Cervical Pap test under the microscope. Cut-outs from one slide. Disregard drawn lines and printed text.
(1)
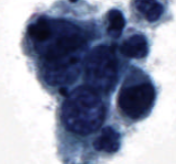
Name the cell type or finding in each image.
The finding here is atypical squamous cells, cannot exclude HSIL (ASC-H).
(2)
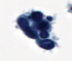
Interpretation: atypical squamous cells, cannot exclude HSIL (ASC-H).
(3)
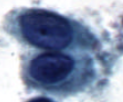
Seen here: squamous metaplasia (category: non-neoplastic finding).
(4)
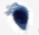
Seen here: atypical squamous cells, cannot exclude HSIL (ASC-H) (category: epithelial cell abnormality, squamous).